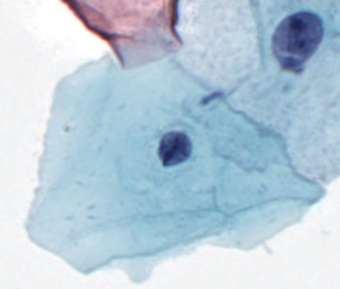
Gynecologic cytology (Pap test).
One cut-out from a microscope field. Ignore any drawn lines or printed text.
Finding: intermediate squamous cell(s)
Category: normal cellular component